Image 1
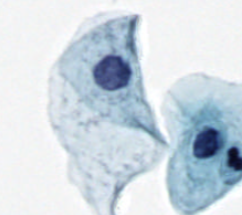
Pap test, light microscopy.
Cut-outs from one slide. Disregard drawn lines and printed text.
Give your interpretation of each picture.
Intermediate squamous cell(s). Category: normal cellular component.
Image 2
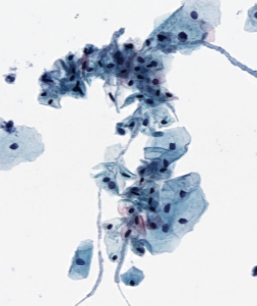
Read as fungal organisms morphologically consistent with Candida spp.